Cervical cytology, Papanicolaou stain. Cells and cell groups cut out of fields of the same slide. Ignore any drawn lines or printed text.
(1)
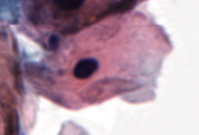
Finding: superficial squamous cell(s)
Category: normal cellular component
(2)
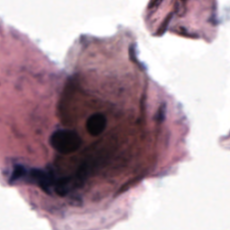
Finding: superficial squamous cell(s)
Category: normal cellular component
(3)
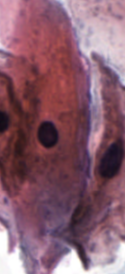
Finding: superficial squamous cell(s)
Category: normal cellular component
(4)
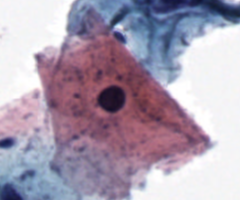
Finding: superficial squamous cell(s)
Category: normal cellular component
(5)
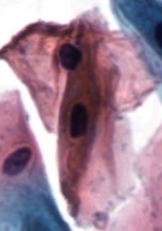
Finding: superficial squamous cell(s)
Category: normal cellular component
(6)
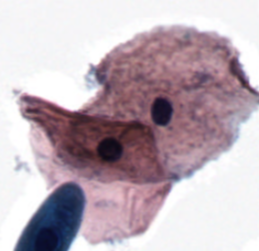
Finding: superficial squamous cell(s)
Category: normal cellular component